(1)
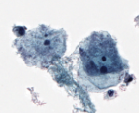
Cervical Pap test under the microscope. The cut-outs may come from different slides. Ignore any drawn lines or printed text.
This shows Gardnerella vaginalis.
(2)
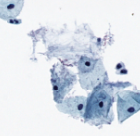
Interpretation: Gardnerella vaginalis.
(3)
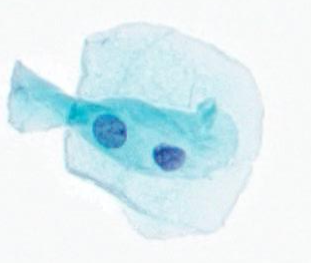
Seen here: intermediate squamous cell(s) (category: normal cellular component).
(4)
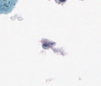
This shows Trichomonas vaginalis.
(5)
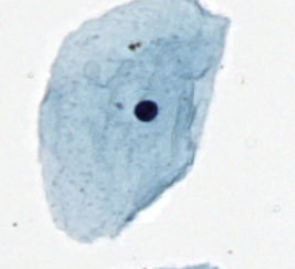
Interpretation: superficial squamous cell(s).
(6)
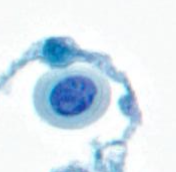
Parabasal cell(s). Category: normal cellular component.
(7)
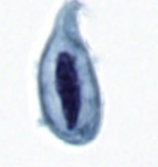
Read as ASC-H.
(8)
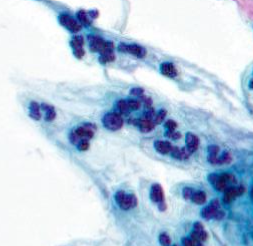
The finding here is neutrophil(s).